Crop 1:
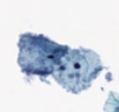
Cervical cytology, Papanicolaou stain.
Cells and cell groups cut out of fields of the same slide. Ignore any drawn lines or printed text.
Finding: Gardnerella vaginalis (shift in flora suggestive of bacterial vaginosis)
Category: organism
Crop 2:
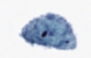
Finding: Gardnerella vaginalis (shift in flora suggestive of bacterial vaginosis)
Category: organism
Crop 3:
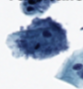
Finding: Gardnerella vaginalis (shift in flora suggestive of bacterial vaginosis)
Category: organism
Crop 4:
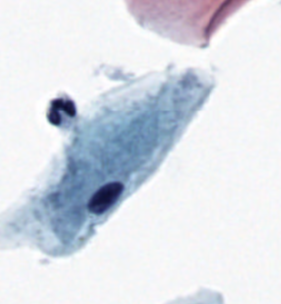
Finding: superficial squamous cell(s)
Category: normal cellular component